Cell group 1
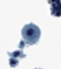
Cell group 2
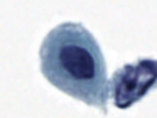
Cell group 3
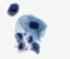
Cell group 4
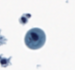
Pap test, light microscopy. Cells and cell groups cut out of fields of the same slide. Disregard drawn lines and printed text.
Cell group 1: squamous metaplasia
Cell group 2: squamous metaplasia
Cell group 3: squamous metaplasia
Cell group 4: squamous metaplasia